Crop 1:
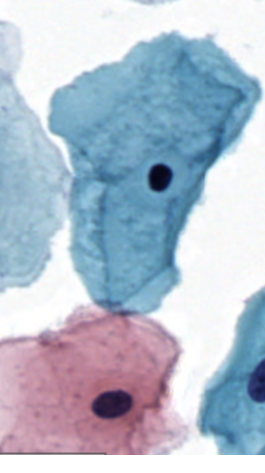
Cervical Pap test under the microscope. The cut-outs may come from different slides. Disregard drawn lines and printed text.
This shows superficial squamous cell(s).
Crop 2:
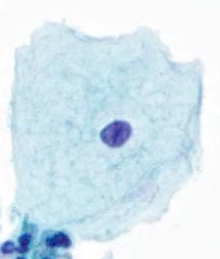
This shows intermediate squamous cell(s).
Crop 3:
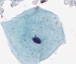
Read as intermediate squamous cell(s).
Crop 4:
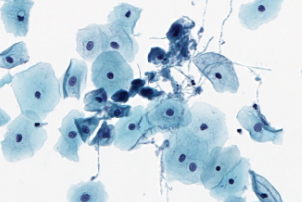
This shows fungal organisms morphologically consistent with Candida spp.
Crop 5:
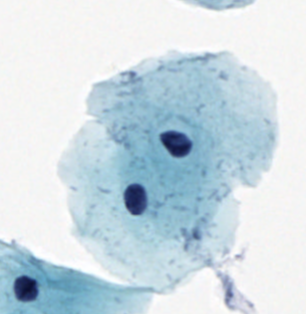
Seen here: intermediate squamous cell(s) (category: normal cellular component).